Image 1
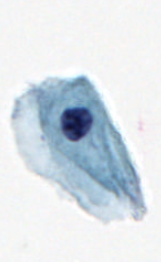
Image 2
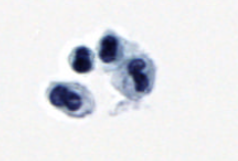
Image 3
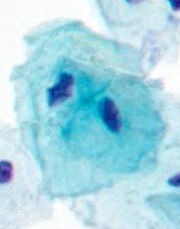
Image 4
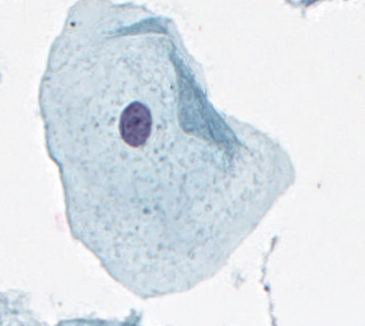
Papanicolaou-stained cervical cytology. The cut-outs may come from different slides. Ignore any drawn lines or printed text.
Image 1: intermediate squamous cell(s)
Image 2: neutrophil(s)
Image 3: intermediate squamous cell(s)
Image 4: intermediate squamous cell(s)